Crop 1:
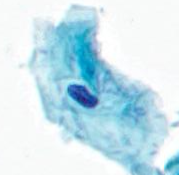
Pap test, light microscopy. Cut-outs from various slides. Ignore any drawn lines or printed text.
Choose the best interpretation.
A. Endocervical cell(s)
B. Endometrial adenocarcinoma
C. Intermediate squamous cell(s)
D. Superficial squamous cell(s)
C. Intermediate squamous cell(s)
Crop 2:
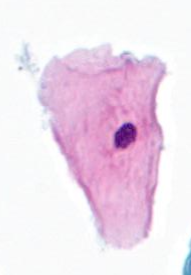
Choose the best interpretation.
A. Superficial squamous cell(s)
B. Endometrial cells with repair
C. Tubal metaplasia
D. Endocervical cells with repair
A. Superficial squamous cell(s)